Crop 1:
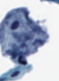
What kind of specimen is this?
Cervical Pap test under the microscope.
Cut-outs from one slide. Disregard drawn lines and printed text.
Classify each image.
Gardnerella vaginalis. Category: organism.
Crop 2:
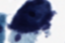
Seen here: Gardnerella vaginalis (category: organism).
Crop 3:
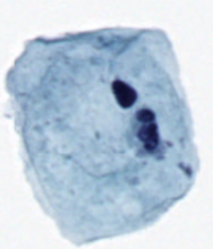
Interpretation: superficial squamous cell(s).